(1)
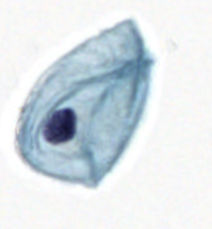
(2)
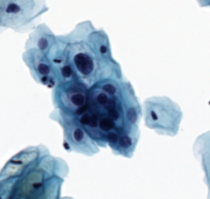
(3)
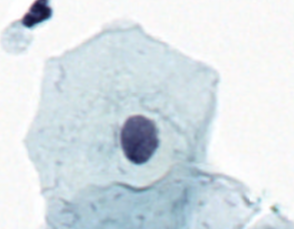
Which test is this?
Cervical Pap test under the microscope.
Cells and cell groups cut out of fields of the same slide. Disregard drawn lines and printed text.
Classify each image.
Image 1: intermediate squamous cell(s)
Image 2: LSIL
Image 3: intermediate squamous cell(s)